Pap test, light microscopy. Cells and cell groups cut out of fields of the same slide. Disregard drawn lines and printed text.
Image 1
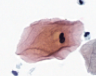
{"finding": "superficial squamous cell(s)", "category": "normal cellular component"}
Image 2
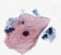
{"finding": "superficial squamous cell(s)", "category": "normal cellular component"}